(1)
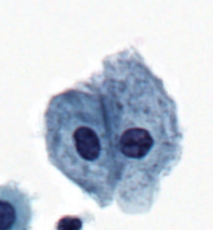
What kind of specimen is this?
Cervical Pap test under the microscope.
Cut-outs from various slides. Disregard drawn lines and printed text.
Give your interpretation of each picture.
Read as intermediate squamous cell(s).
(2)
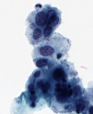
Seen here: HSIL (category: epithelial cell abnormality, squamous).
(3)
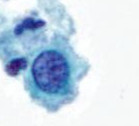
Atypical squamous cells of undetermined significance (ASC-US).